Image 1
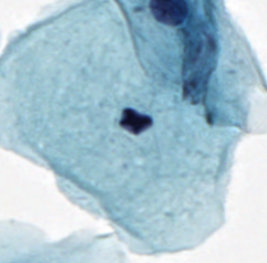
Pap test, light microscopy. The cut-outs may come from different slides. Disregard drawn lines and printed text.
Interpretation: superficial squamous cell(s).
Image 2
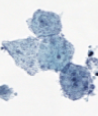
Gardnerella vaginalis (shift in flora suggestive of bacterial vaginosis). Category: organism.
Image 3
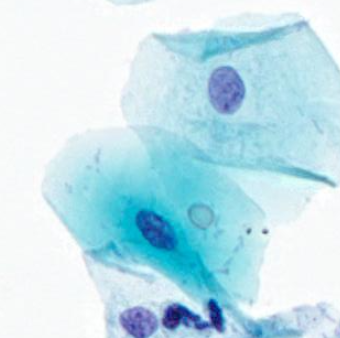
Seen here: intermediate squamous cell(s) (category: normal cellular component).
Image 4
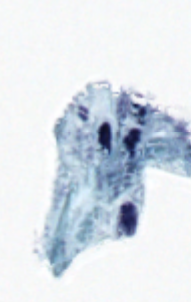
The finding here is intermediate squamous cell(s).
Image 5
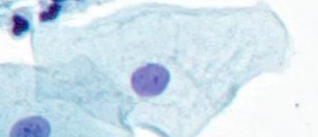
Interpretation: intermediate squamous cell(s).